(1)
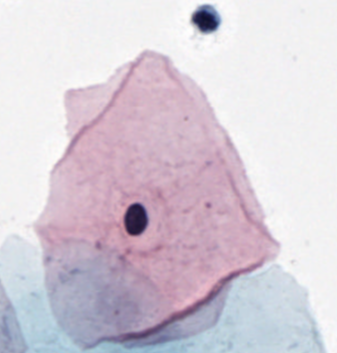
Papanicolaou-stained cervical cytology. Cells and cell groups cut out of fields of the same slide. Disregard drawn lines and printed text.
This shows superficial squamous cell(s).
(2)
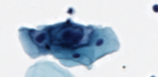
Intermediate squamous cell(s).
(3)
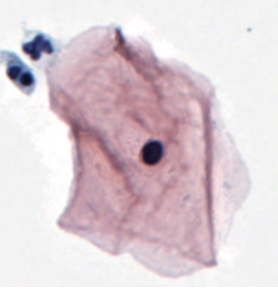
The finding here is superficial squamous cell(s).
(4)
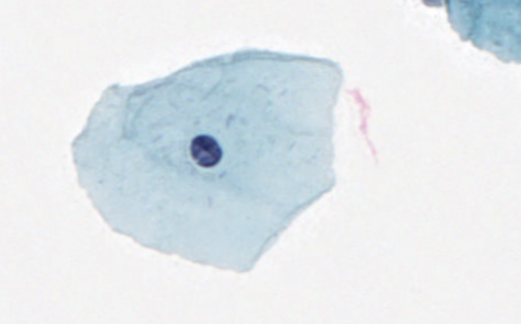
This shows intermediate squamous cell(s).
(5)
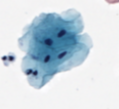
Seen here: intermediate squamous cell(s) (category: normal cellular component).
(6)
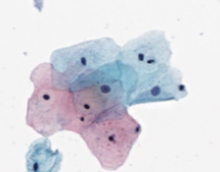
Interpretation: intermediate squamous cell(s).